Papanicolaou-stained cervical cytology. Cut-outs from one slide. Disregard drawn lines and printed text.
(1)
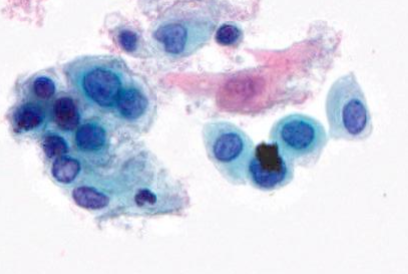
Seen here: HSIL (category: epithelial cell abnormality, squamous).
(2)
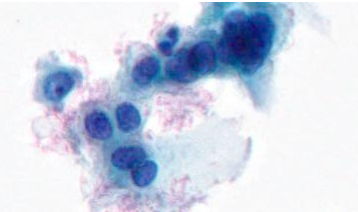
Interpretation: HSIL.
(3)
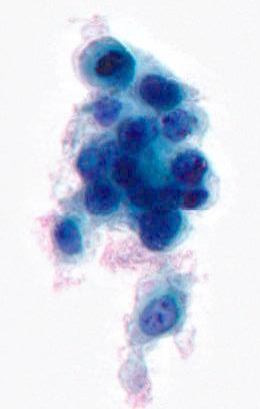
HSIL.